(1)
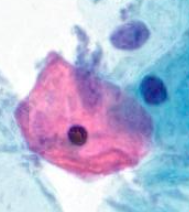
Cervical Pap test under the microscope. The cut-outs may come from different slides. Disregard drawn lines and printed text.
Read as superficial squamous cell(s).
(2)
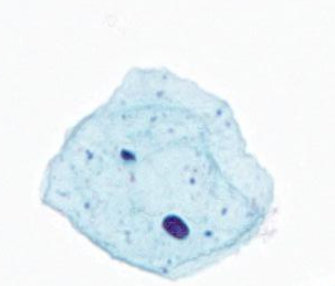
Read as superficial squamous cell(s).
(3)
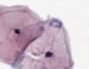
The finding here is superficial squamous cell(s).
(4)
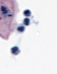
Read as neutrophil(s).